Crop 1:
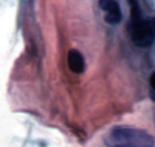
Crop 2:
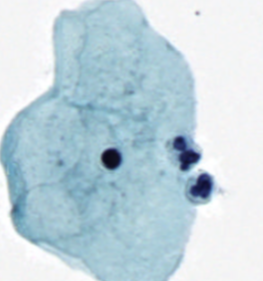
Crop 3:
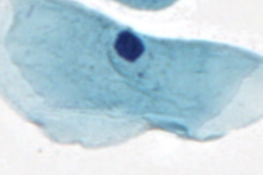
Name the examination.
Cervical cytology, Papanicolaou stain.
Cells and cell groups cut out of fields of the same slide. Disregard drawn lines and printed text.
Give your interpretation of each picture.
Crop 1: superficial squamous cell(s)
Crop 2: superficial squamous cell(s)
Crop 3: superficial squamous cell(s)